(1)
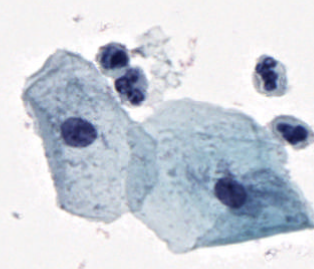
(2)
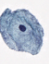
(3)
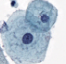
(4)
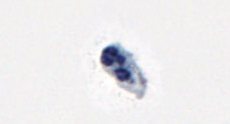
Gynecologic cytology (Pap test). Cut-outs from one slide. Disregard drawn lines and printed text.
Image 1: intermediate squamous cell(s)
Image 2: intermediate squamous cell(s)
Image 3: intermediate squamous cell(s)
Image 4: neutrophil(s)